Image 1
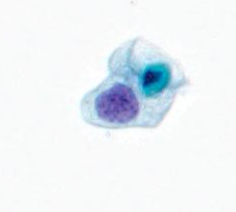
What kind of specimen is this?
Cervical cytology, Papanicolaou stain.
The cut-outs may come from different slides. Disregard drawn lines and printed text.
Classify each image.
HSIL. Category: epithelial cell abnormality, squamous.
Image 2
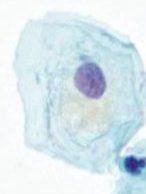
Seen here: intermediate squamous cell(s) (category: normal cellular component).
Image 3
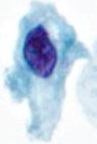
The finding here is atypical squamous cells, cannot exclude HSIL (ASC-H).
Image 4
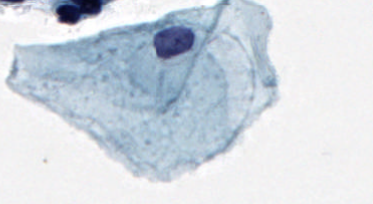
Interpretation: intermediate squamous cell(s).